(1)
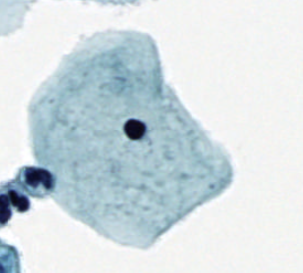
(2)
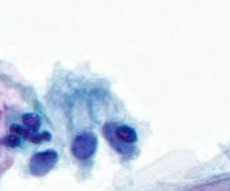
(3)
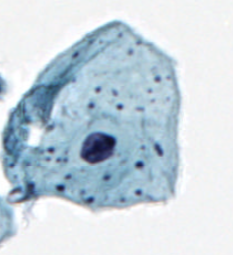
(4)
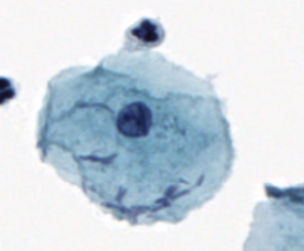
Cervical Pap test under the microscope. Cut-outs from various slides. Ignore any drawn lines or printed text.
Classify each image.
Image 1: superficial squamous cell(s)
Image 2: endocervical cell(s)
Image 3: intermediate squamous cell(s)
Image 4: intermediate squamous cell(s)